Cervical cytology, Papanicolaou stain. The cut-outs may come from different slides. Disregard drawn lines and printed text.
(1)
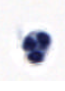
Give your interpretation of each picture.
The finding here is neutrophil(s).
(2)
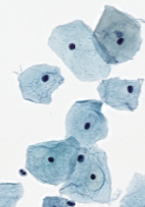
Intermediate squamous cell(s).
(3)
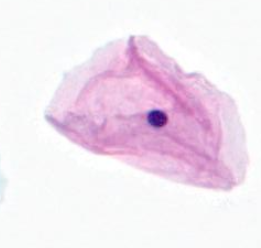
The finding here is superficial squamous cell(s).
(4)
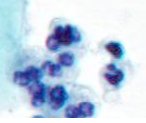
The finding here is neutrophil(s).
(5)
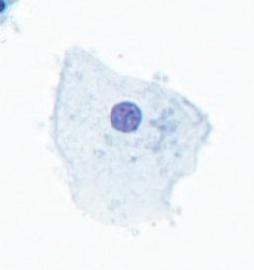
Intermediate squamous cell(s).